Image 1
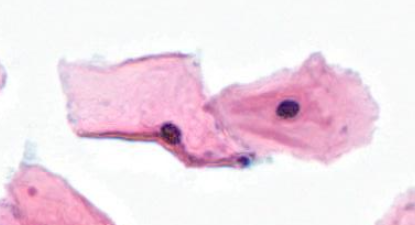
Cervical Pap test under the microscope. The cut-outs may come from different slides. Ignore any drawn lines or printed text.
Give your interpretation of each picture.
This shows superficial squamous cell(s).
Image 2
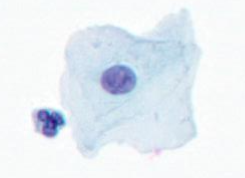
Intermediate squamous cell(s).
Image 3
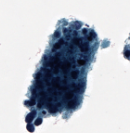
Read as HSIL.
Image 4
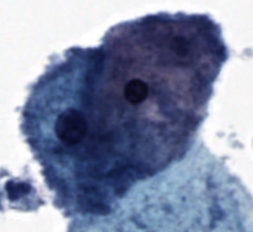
The finding here is Gardnerella vaginalis.
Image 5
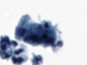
This shows endocervical glandular cell(s).